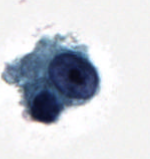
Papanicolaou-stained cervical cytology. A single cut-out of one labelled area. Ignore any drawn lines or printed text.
High-grade squamous intraepithelial lesion (HSIL). Category: epithelial cell abnormality, squamous.